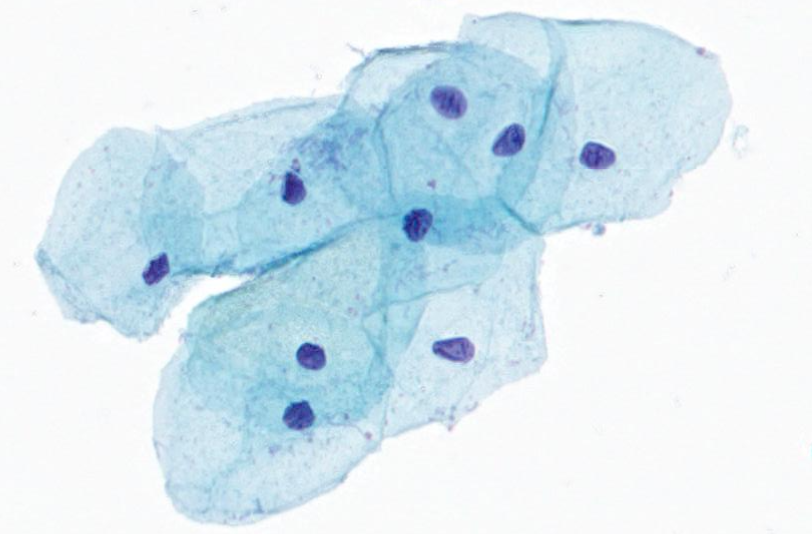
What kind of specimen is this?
Pap test, light microscopy.
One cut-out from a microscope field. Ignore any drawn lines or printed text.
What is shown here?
This shows intermediate squamous cell(s).